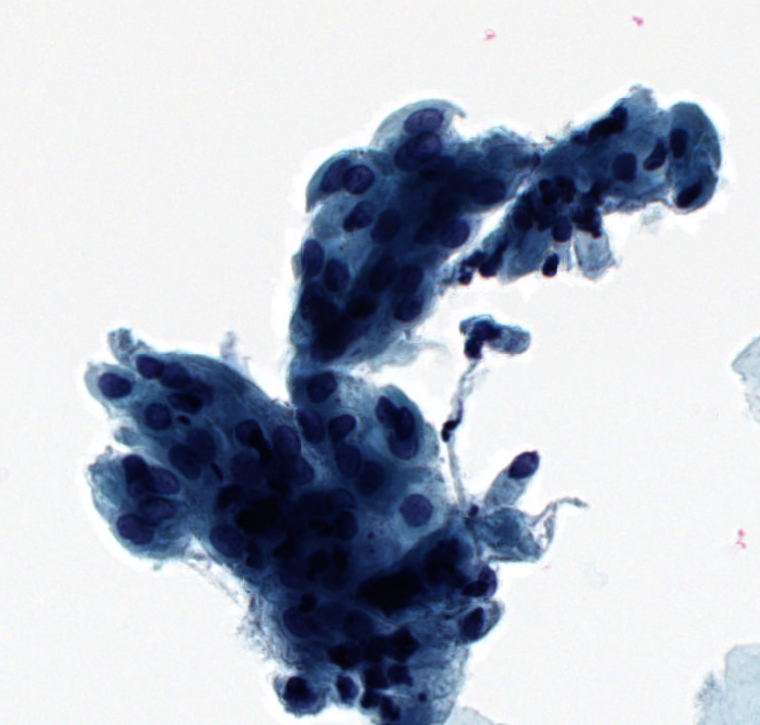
Cervical cytology, Papanicolaou stain.
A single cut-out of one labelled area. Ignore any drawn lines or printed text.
Finding: squamous metaplasia
Category: non-neoplastic finding